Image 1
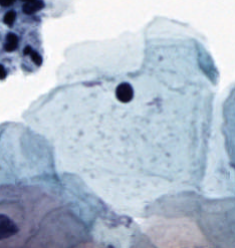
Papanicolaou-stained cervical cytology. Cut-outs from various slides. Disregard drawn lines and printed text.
This shows superficial squamous cell(s).
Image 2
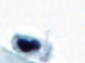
The finding here is neutrophil(s).
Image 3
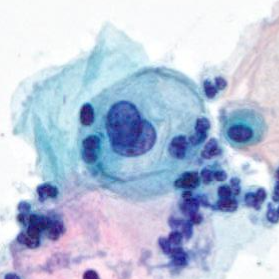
Interpretation: low-grade squamous intraepithelial lesion (LSIL).
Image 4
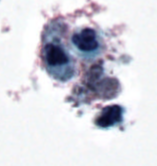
Read as neutrophil(s).
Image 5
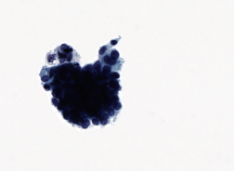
Atypical squamous cells, cannot exclude HSIL (ASC-H). Category: epithelial cell abnormality, squamous.
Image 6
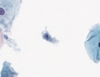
Interpretation: Trichomonas vaginalis.
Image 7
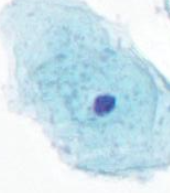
This shows superficial squamous cell(s).
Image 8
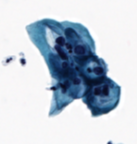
Seen here: low-grade squamous intraepithelial lesion (LSIL) (category: epithelial cell abnormality, squamous).